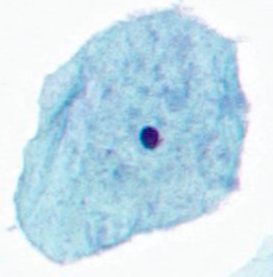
Cervical Pap test under the microscope.
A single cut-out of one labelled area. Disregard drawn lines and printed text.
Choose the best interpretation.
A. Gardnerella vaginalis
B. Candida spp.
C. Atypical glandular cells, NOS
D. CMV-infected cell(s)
A. Gardnerella vaginalis